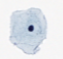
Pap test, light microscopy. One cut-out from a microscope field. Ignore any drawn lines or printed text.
{"finding": "superficial squamous cell(s)", "category": "normal cellular component"}